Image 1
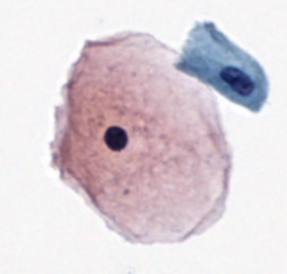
Cervical Pap test under the microscope.
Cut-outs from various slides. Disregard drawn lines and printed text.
{"finding": "superficial squamous cell(s)", "category": "normal cellular component"}
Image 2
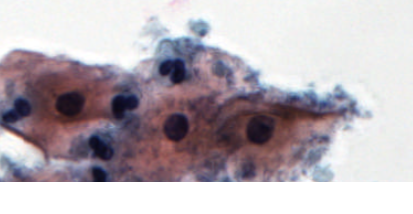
{"finding": "Gardnerella vaginalis", "category": "organism"}
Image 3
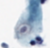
{"finding": "squamous cell(s) with a perinuclear halo"}
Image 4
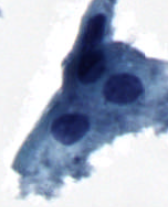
{"finding": "parabasal cell(s)", "category": "normal cellular component"}
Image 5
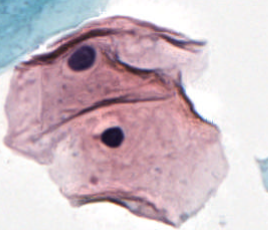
{"finding": "superficial squamous cell(s)", "category": "normal cellular component"}
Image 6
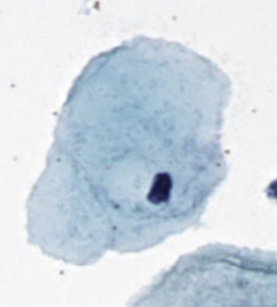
{"finding": "superficial squamous cell(s)", "category": "normal cellular component"}